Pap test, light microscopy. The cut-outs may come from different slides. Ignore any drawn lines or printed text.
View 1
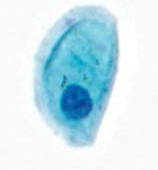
Seen here: squamous metaplasia (category: non-neoplastic finding).
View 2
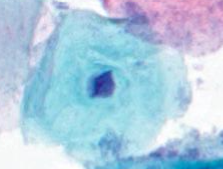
Read as superficial squamous cell(s).
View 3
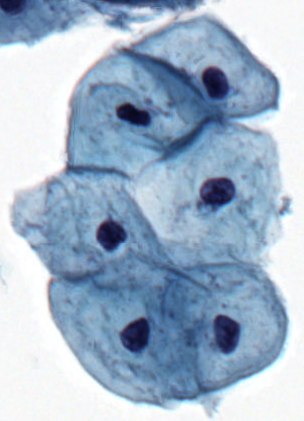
Intermediate squamous cell(s). Category: normal cellular component.
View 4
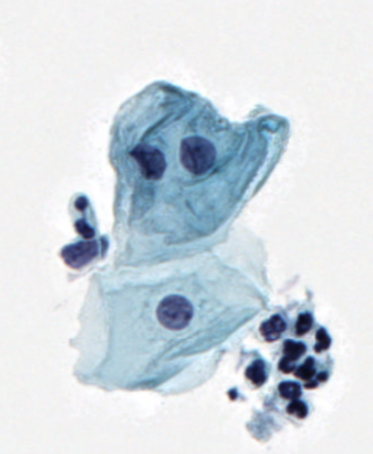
The finding here is intermediate squamous cell(s).